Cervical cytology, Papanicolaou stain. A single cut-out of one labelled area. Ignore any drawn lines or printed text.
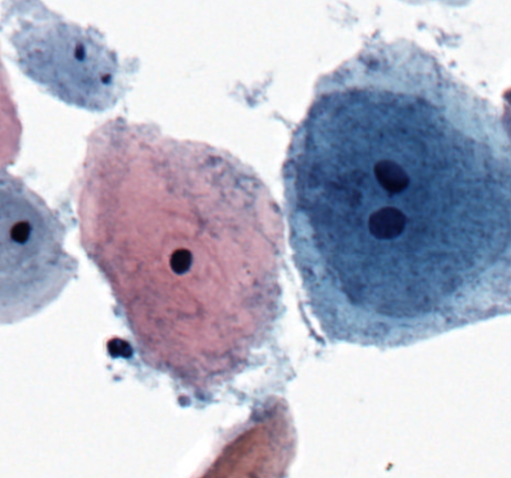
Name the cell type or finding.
The finding here is Gardnerella vaginalis (shift in flora suggestive of bacterial vaginosis).